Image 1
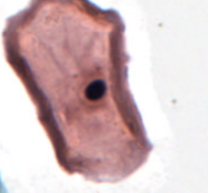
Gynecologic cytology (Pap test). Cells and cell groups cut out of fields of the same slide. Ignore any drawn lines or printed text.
This shows superficial squamous cell(s).
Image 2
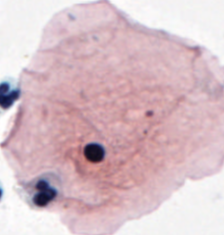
Seen here: superficial squamous cell(s) (category: normal cellular component).
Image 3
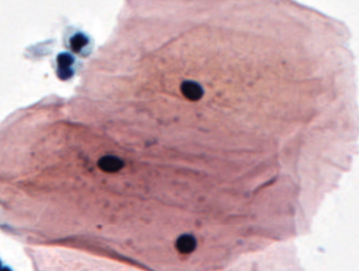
Interpretation: superficial squamous cell(s).